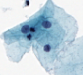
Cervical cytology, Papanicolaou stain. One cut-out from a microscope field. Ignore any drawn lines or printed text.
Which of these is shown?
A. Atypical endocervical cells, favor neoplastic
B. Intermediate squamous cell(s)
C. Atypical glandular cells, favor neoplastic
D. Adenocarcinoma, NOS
B. Intermediate squamous cell(s)